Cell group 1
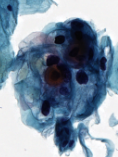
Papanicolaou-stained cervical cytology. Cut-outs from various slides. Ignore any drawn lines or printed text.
Finding: low-grade squamous intraepithelial lesion (LSIL)
Category: epithelial cell abnormality, squamous
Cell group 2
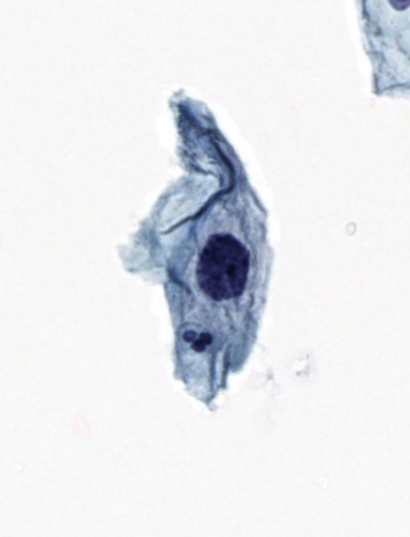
Finding: low-grade squamous intraepithelial lesion (LSIL)
Category: epithelial cell abnormality, squamous